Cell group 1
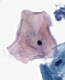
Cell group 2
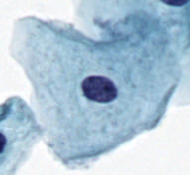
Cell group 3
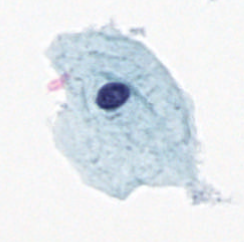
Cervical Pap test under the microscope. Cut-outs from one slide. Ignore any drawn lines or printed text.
Cell group 1: superficial squamous cell(s)
Cell group 2: intermediate squamous cell(s)
Cell group 3: intermediate squamous cell(s)